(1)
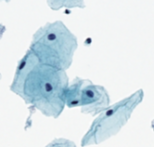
Gynecologic cytology (Pap test).
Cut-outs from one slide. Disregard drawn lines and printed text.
Finding: intermediate squamous cell(s)
Category: normal cellular component
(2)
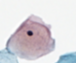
Finding: superficial squamous cell(s)
Category: normal cellular component
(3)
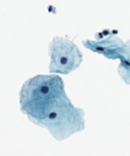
Finding: intermediate squamous cell(s)
Category: normal cellular component
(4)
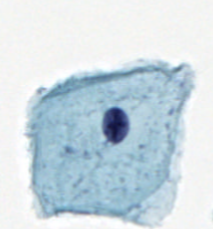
Finding: intermediate squamous cell(s)
Category: normal cellular component
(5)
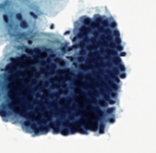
Finding: endocervical cell(s)
Category: normal cellular component